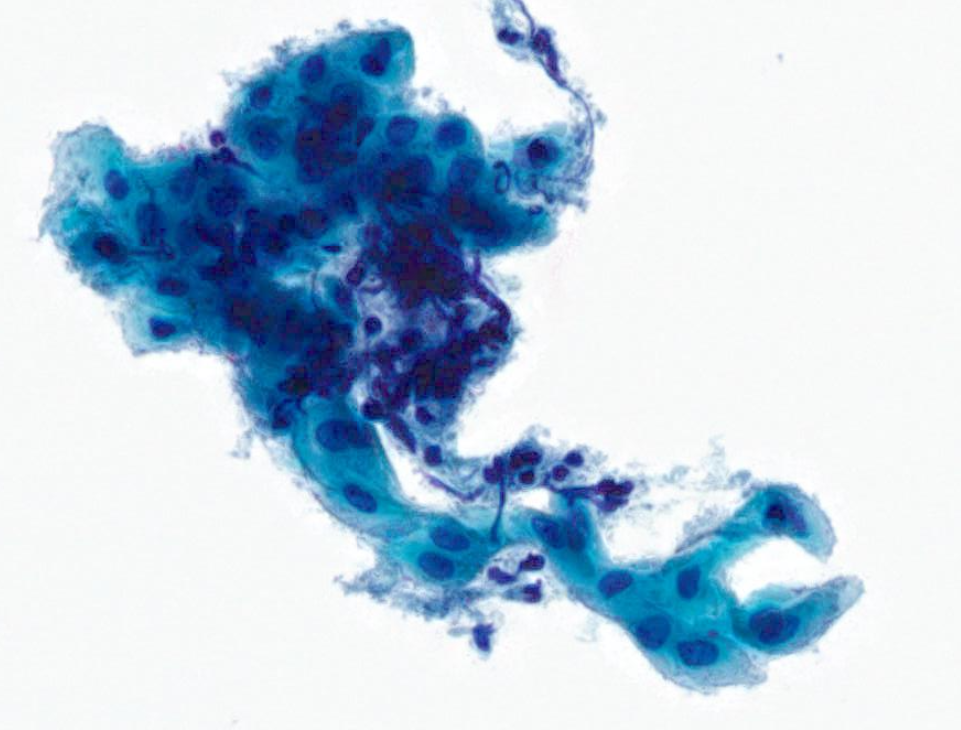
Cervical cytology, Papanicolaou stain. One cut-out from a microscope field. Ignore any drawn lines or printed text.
{"finding": "parabasal cell(s)", "category": "normal cellular component"}